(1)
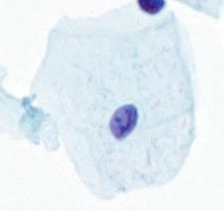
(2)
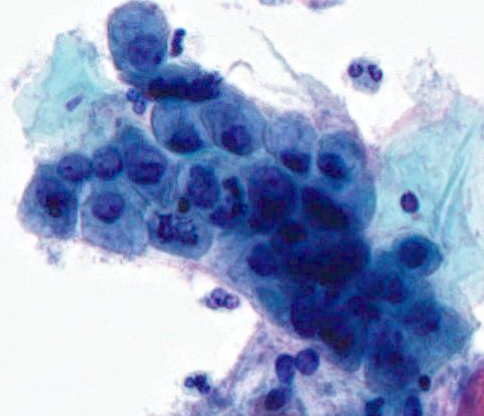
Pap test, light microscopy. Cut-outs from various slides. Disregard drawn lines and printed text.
Image 1: ASC-US
Image 2: endocervical glandular cell(s)